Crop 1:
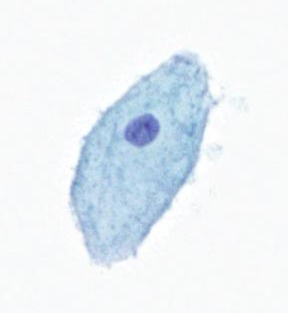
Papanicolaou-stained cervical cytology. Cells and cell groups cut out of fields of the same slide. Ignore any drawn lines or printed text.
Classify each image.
Intermediate squamous cell(s). Category: normal cellular component.
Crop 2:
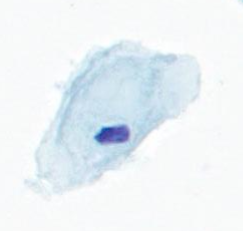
The finding here is superficial squamous cell(s).
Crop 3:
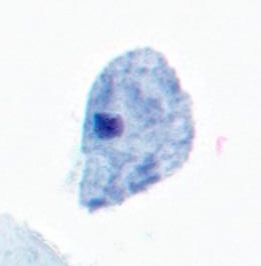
The finding here is Gardnerella vaginalis (shift in flora suggestive of bacterial vaginosis).
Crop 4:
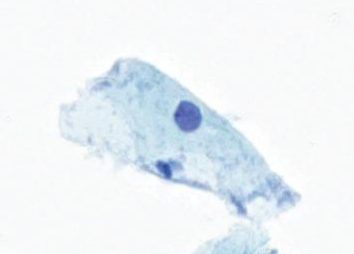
Seen here: intermediate squamous cell(s) (category: normal cellular component).
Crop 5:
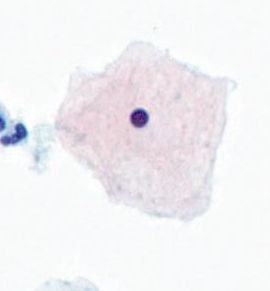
Superficial squamous cell(s). Category: normal cellular component.